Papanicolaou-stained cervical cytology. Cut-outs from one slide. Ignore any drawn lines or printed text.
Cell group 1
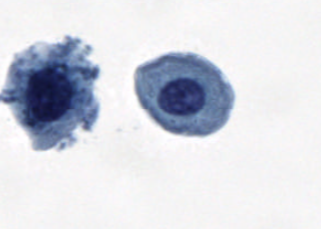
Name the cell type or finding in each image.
Parabasal cell(s).
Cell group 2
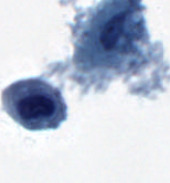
Parabasal cell(s).
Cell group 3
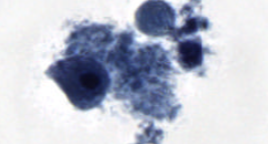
Parabasal cell(s). Category: normal cellular component.
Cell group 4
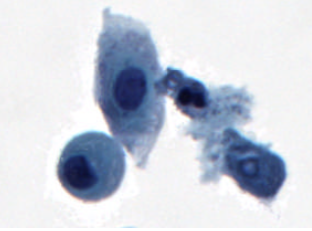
Interpretation: parabasal cell(s).
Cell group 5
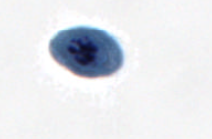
Basal cell(s).